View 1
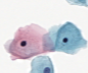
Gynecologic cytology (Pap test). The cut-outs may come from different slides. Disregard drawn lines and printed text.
Interpretation: superficial squamous cell(s).
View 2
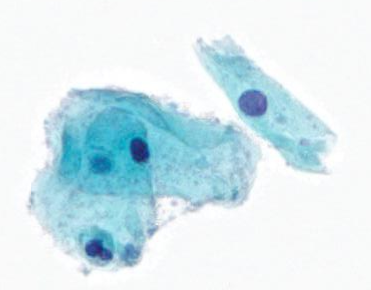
Read as intermediate squamous cell(s).
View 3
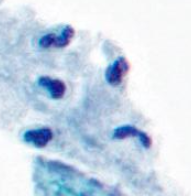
Interpretation: polymorphonuclear neutrophil(s).